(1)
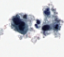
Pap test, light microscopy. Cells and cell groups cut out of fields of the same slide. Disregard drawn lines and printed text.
ASC-H. Category: epithelial cell abnormality, squamous.
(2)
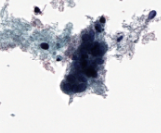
Interpretation: high-grade squamous intraepithelial lesion (HSIL).
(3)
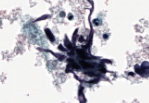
High-grade squamous intraepithelial lesion (HSIL).
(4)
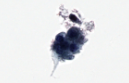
This shows high-grade squamous intraepithelial lesion (HSIL).
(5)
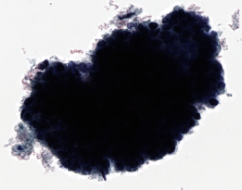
The finding here is high-grade squamous intraepithelial lesion (HSIL).